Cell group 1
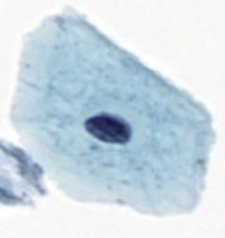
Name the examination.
Papanicolaou-stained cervical cytology.
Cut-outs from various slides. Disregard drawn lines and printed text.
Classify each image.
Interpretation: intermediate squamous cell(s).
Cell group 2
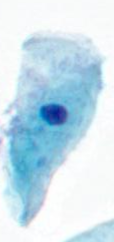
This shows intermediate squamous cell(s).
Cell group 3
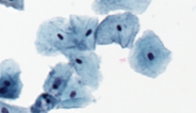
Superficial squamous cell(s). Category: normal cellular component.
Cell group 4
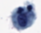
The finding here is ASC-US.
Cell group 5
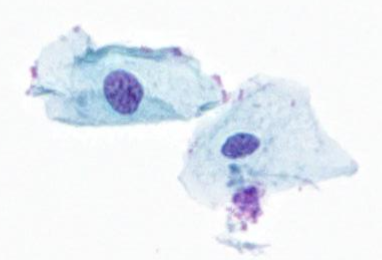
Intermediate squamous cell(s).
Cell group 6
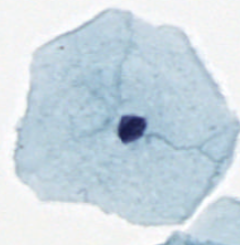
Intermediate squamous cell(s). Category: normal cellular component.
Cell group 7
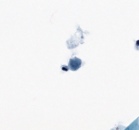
This shows Trichomonas vaginalis.
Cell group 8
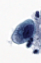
Seen here: LSIL (category: epithelial cell abnormality, squamous).